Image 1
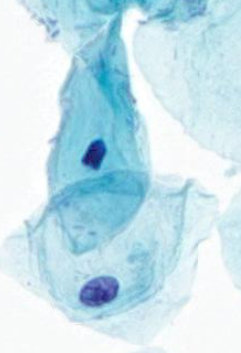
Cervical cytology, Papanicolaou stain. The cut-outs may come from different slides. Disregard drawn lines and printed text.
Superficial squamous cell(s).
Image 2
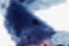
This shows shift in flora suggestive of bacterial vaginosis.